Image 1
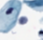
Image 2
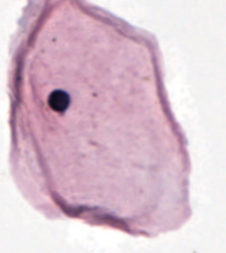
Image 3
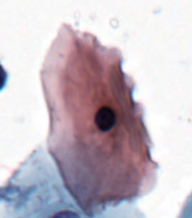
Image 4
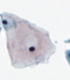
Pap test, light microscopy.
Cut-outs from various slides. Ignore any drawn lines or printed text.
{"image_1": "Trichomonas vaginalis", "image_2": "superficial squamous cell(s)", "image_3": "superficial squamous cell(s)", "image_4": "superficial squamous cell(s)"}